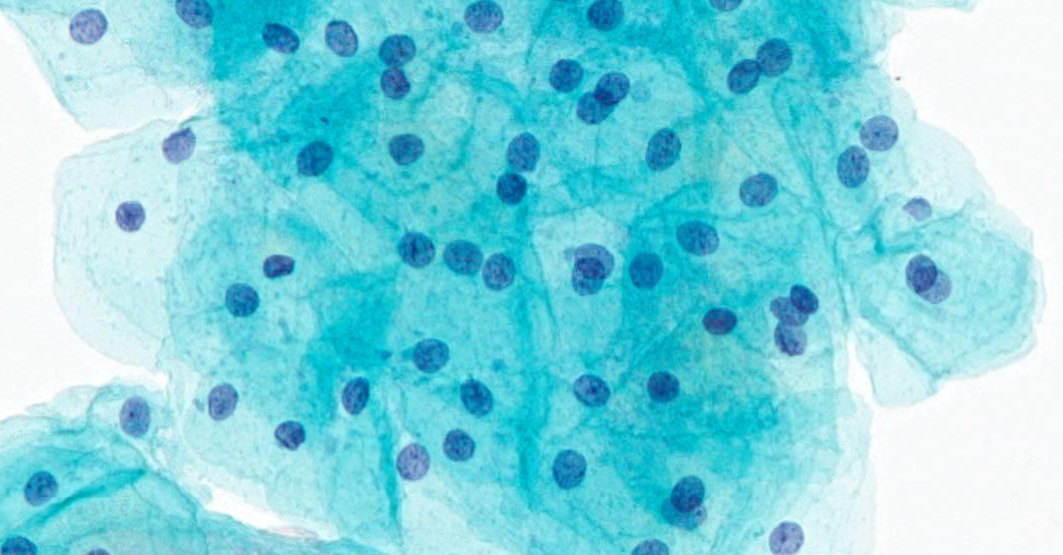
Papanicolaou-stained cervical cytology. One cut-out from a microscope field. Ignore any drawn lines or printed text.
{"finding": "intermediate squamous cell(s)", "category": "normal cellular component"}